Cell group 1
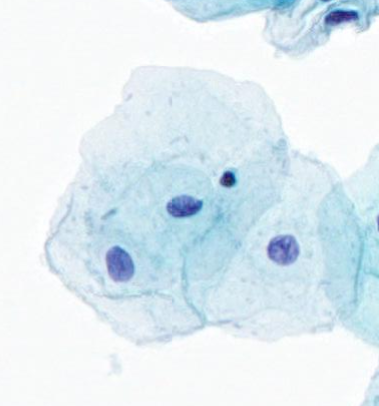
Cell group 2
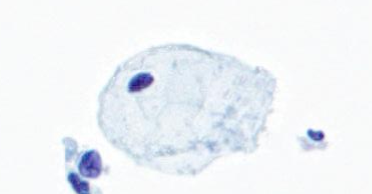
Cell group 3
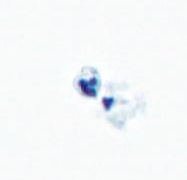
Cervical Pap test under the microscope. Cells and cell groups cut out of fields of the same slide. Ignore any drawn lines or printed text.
Cell group 1: intermediate squamous cell(s)
Cell group 2: superficial squamous cell(s)
Cell group 3: polymorphonuclear neutrophil(s)